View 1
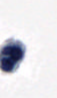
Gynecologic cytology (Pap test).
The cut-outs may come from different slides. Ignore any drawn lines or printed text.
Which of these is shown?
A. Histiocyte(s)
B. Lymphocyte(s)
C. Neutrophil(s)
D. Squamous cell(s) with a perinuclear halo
C. Neutrophil(s)
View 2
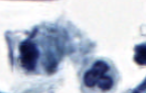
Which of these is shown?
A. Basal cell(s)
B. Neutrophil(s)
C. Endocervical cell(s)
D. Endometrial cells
B. Neutrophil(s)